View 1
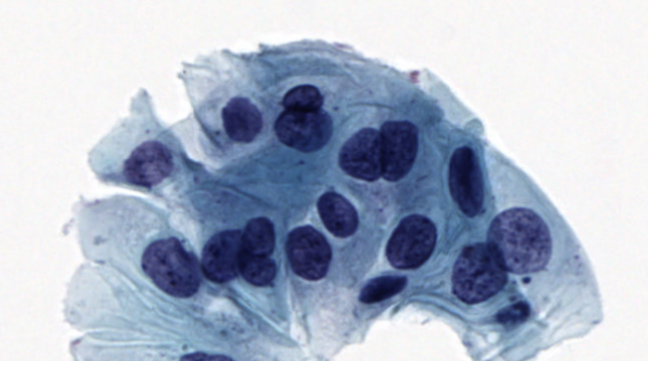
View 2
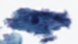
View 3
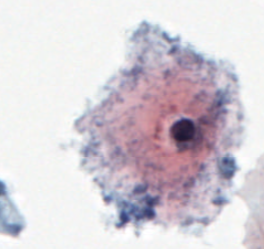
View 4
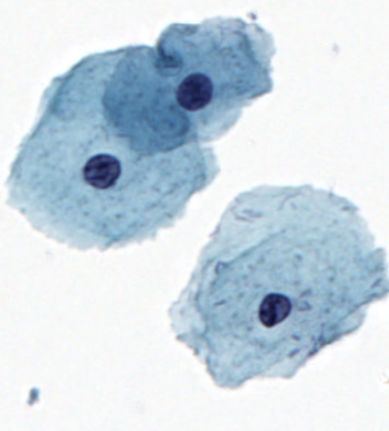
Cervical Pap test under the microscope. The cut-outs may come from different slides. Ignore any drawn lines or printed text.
View 1: high-grade squamous intraepithelial lesion (HSIL)
View 2: shift in flora suggestive of bacterial vaginosis
View 3: shift in flora suggestive of bacterial vaginosis
View 4: intermediate squamous cell(s)